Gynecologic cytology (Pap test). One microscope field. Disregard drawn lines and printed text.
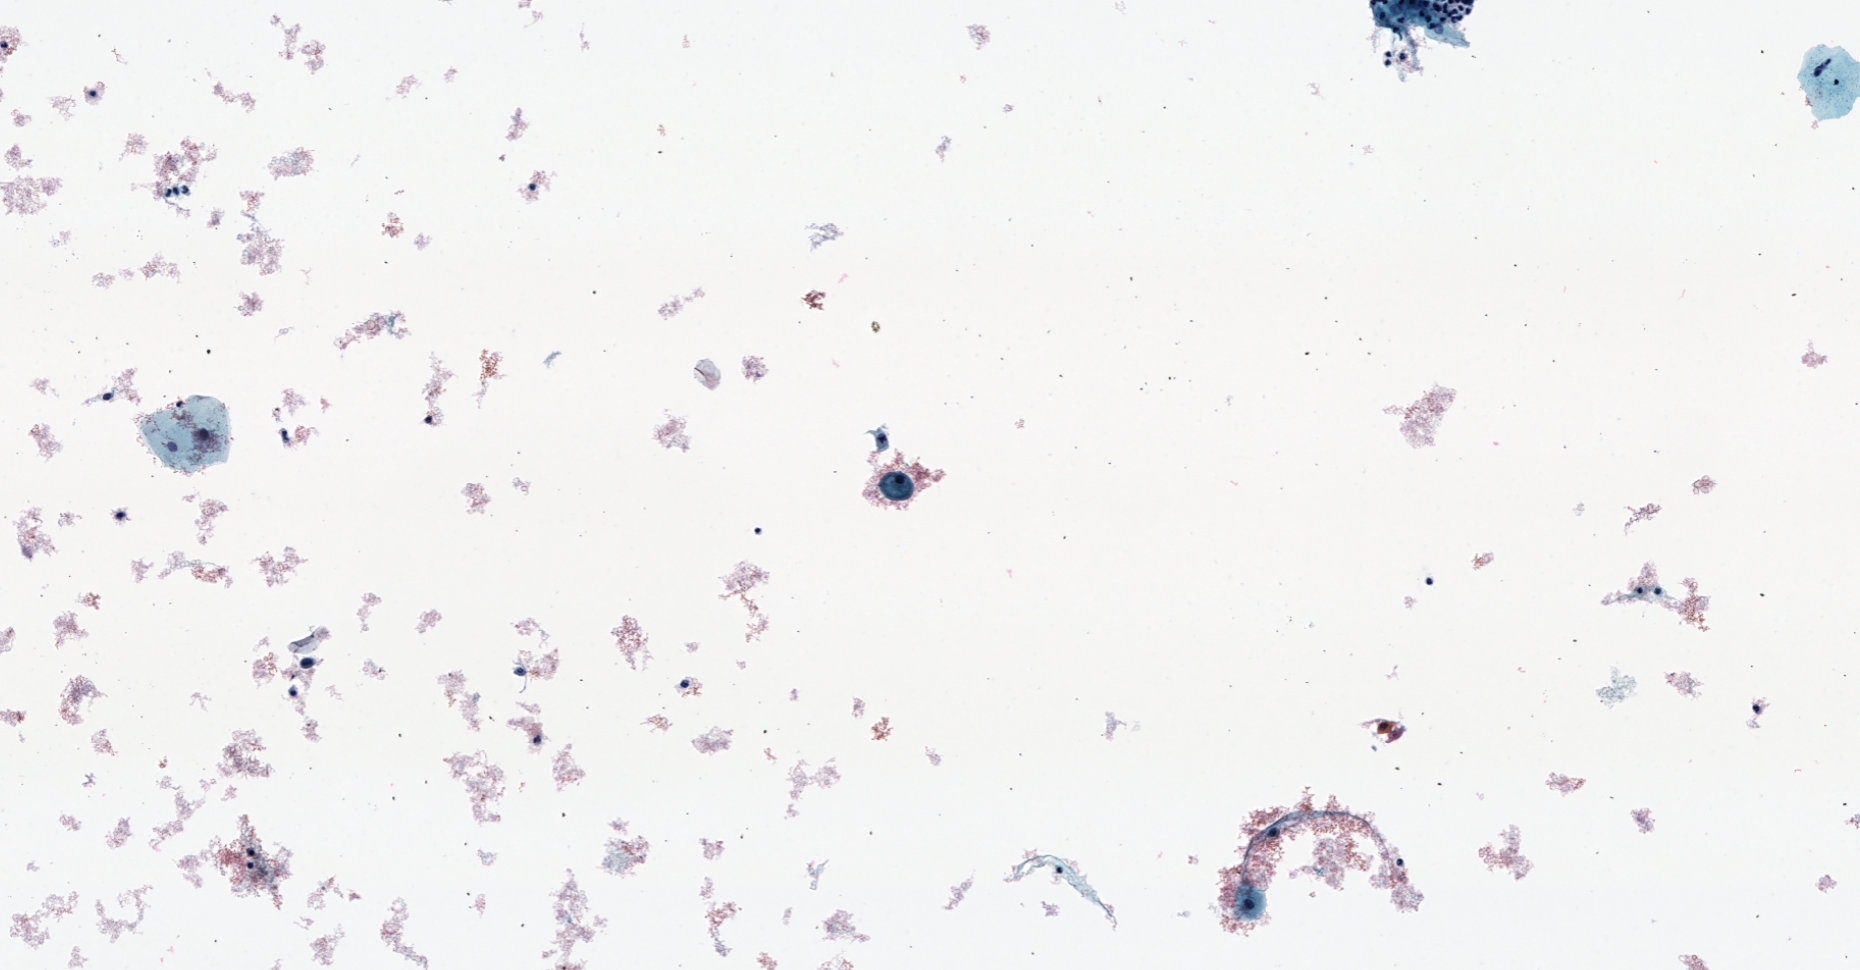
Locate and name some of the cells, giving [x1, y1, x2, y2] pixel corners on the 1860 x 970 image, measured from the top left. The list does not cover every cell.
- [393, 388, 450, 455]: neutrophil(s)
- [513, 169, 571, 214]: lymphocyte(s)
- [740, 510, 782, 553]: lymphocyte(s)
- [812, 407, 991, 554]: parabasal cell(s)
- [1349, 683, 1430, 777]: ASC-H
- [1617, 544, 1693, 618]: neutrophil(s)